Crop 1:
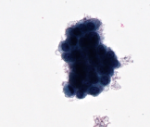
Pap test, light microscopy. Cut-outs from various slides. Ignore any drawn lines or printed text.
The finding here is atypical squamous cells, cannot exclude HSIL (ASC-H).
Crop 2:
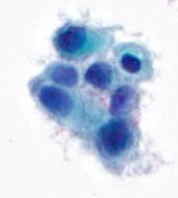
HSIL.